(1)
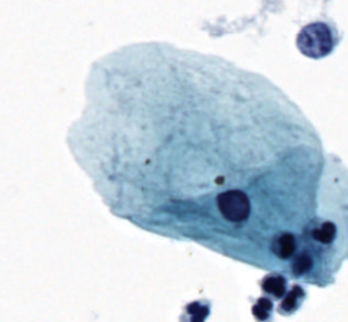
Pap test, light microscopy.
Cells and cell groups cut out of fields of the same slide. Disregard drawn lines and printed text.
Intermediate squamous cell(s).
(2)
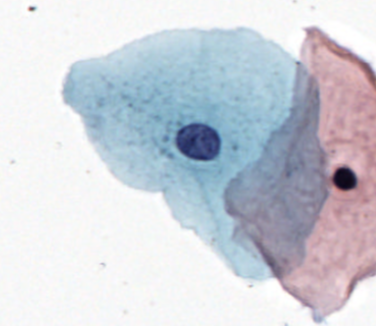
Interpretation: intermediate squamous cell(s).